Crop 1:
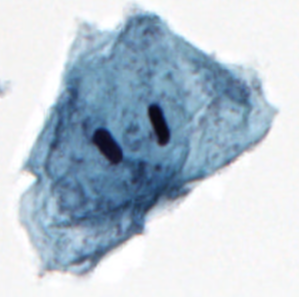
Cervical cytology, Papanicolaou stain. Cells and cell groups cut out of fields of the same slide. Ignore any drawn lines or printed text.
Finding: superficial squamous cell(s)
Category: normal cellular component
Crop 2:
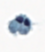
Finding: endocervical glandular cell(s)
Category: normal cellular component
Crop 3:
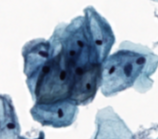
Finding: superficial squamous cell(s)
Category: normal cellular component
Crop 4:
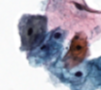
Finding: Gardnerella vaginalis (shift in flora suggestive of bacterial vaginosis)
Category: organism
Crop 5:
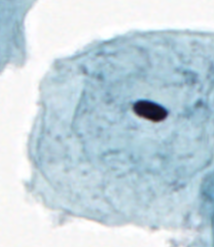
Finding: superficial squamous cell(s)
Category: normal cellular component
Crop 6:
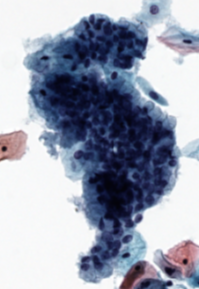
Finding: endocervical glandular cell(s)
Category: normal cellular component